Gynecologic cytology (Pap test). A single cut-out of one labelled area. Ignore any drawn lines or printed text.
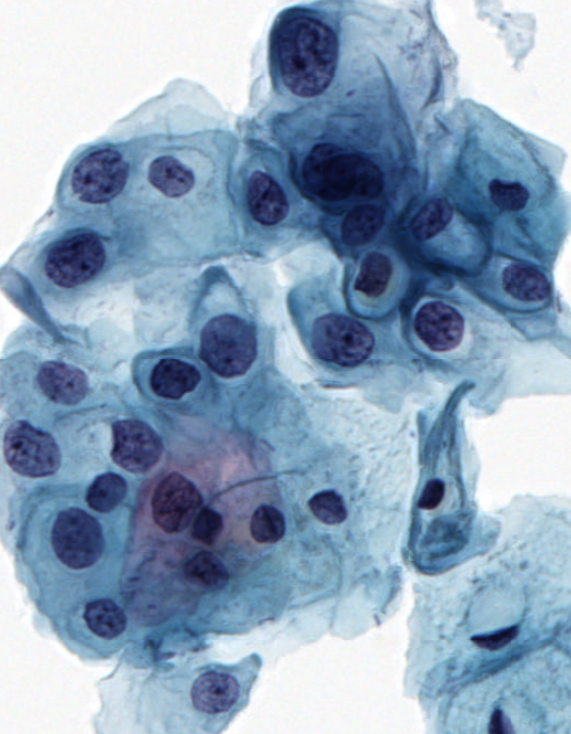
Read as LSIL.